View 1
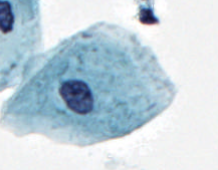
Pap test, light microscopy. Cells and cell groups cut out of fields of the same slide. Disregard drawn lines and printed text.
Interpretation: intermediate squamous cell(s).
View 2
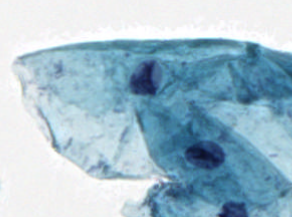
Seen here: intermediate squamous cell(s) (category: normal cellular component).
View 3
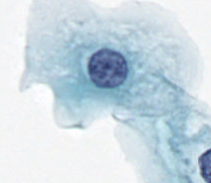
Intermediate squamous cell(s). Category: normal cellular component.
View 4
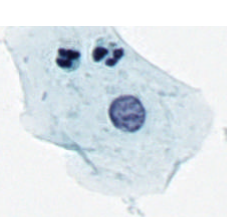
Read as intermediate squamous cell(s).
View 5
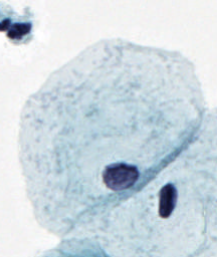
This shows intermediate squamous cell(s).
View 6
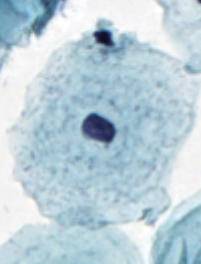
The finding here is intermediate squamous cell(s).
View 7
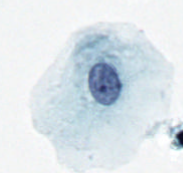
Seen here: intermediate squamous cell(s) (category: normal cellular component).
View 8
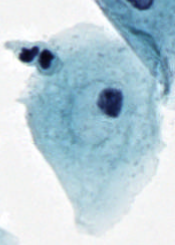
Intermediate squamous cell(s).